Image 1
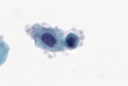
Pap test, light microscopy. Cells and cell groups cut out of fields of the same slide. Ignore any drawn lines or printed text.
The finding here is HSIL.
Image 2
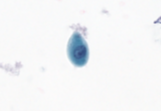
Parabasal cell(s).
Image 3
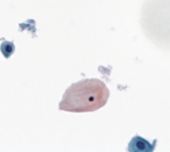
Interpretation: superficial squamous cell(s).